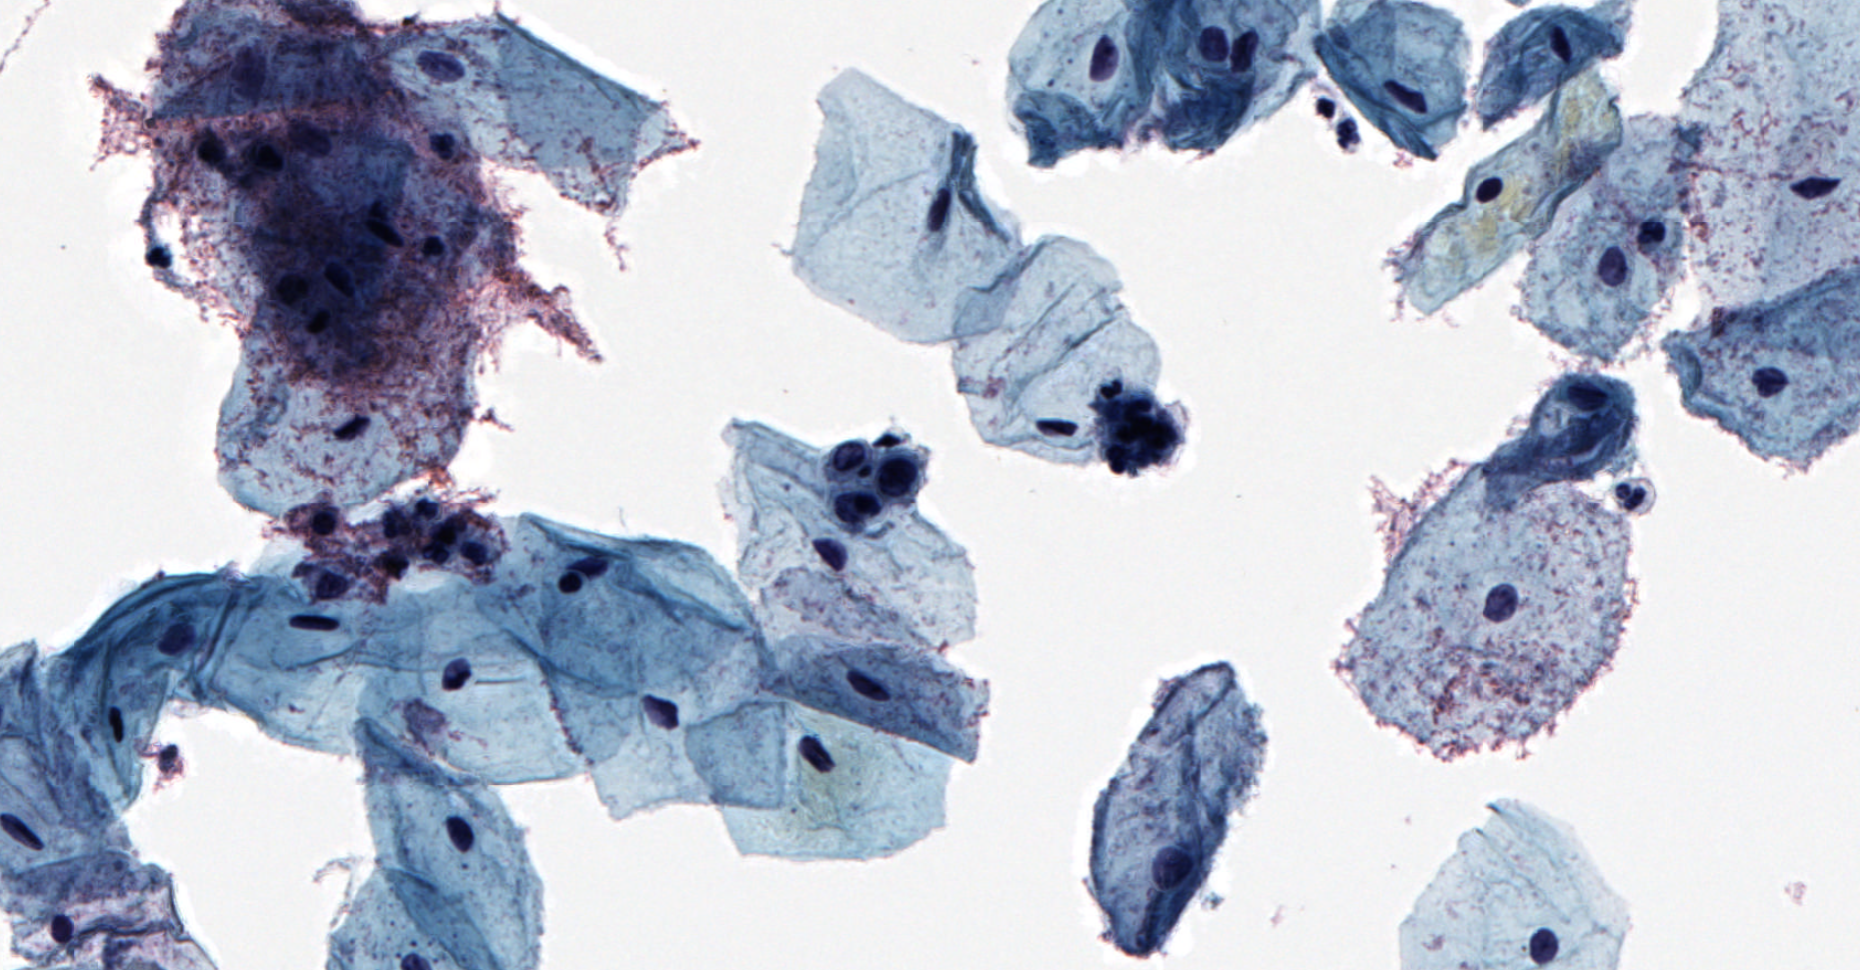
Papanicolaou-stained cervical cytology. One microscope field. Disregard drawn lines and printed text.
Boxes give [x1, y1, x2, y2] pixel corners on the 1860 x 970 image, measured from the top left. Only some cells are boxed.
Superficial squamous cell(s) at [522, 537, 984, 869]
Atypical squamous cells, cannot exclude HSIL (ASC-H) at [808, 406, 944, 544]
Superficial squamous cell(s) at [906, 209, 1205, 475]
Shift in flora suggestive of bacterial vaginosis at [1068, 650, 1284, 970]
Shift in flora suggestive of bacterial vaginosis at [1351, 403, 1654, 768]